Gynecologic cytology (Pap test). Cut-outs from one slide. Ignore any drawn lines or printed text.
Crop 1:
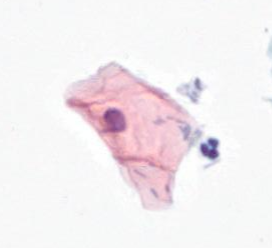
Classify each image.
Superficial squamous cell(s).
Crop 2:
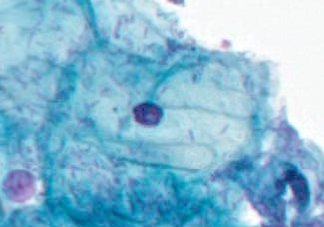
This shows intermediate squamous cell(s).
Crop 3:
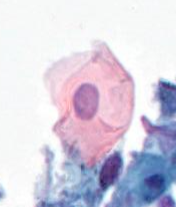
Interpretation: atypical squamous cells of undetermined significance (ASC-US).
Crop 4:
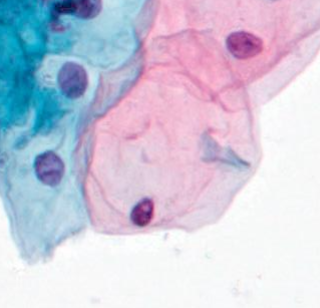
Superficial squamous cell(s).